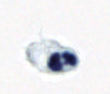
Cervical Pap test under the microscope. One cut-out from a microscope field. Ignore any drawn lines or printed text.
The finding here is polymorphonuclear neutrophil(s).